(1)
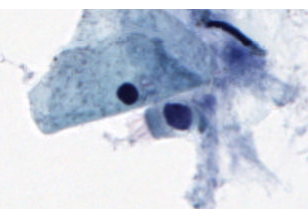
Cervical cytology, Papanicolaou stain.
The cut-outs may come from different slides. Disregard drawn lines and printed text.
Finding: intermediate squamous cell(s)
Category: normal cellular component
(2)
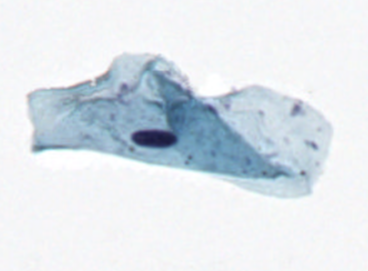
Finding: superficial squamous cell(s)
Category: normal cellular component
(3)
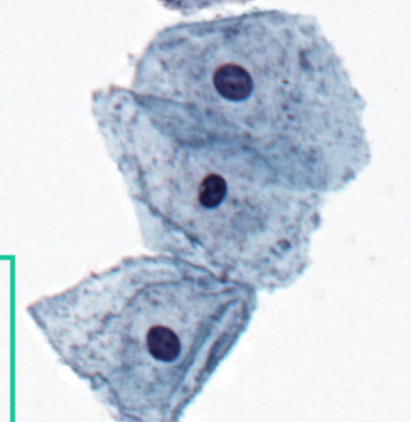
Finding: Gardnerella vaginalis
Category: organism